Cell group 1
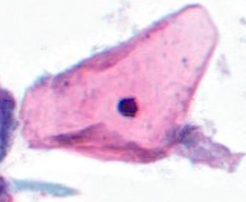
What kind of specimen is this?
Cervical cytology, Papanicolaou stain.
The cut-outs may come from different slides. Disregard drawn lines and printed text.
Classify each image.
Interpretation: superficial squamous cell(s).
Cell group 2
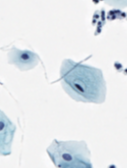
Fungal organisms morphologically consistent with Candida spp.
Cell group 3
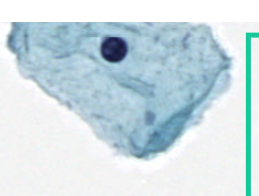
Seen here: intermediate squamous cell(s) (category: normal cellular component).
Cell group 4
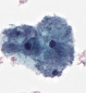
Gardnerella vaginalis.